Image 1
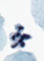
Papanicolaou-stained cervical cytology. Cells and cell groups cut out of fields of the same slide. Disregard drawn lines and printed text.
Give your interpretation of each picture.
This shows polymorphonuclear neutrophil(s).
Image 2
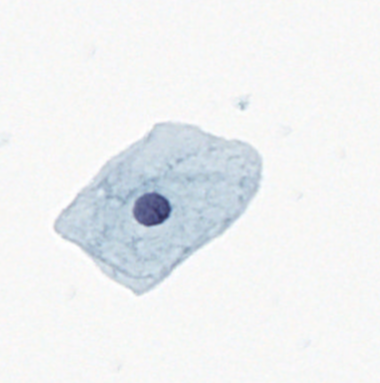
Intermediate squamous cell(s).